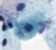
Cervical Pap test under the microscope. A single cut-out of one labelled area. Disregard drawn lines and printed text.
{"finding": "squamous metaplasia", "category": "non-neoplastic finding"}